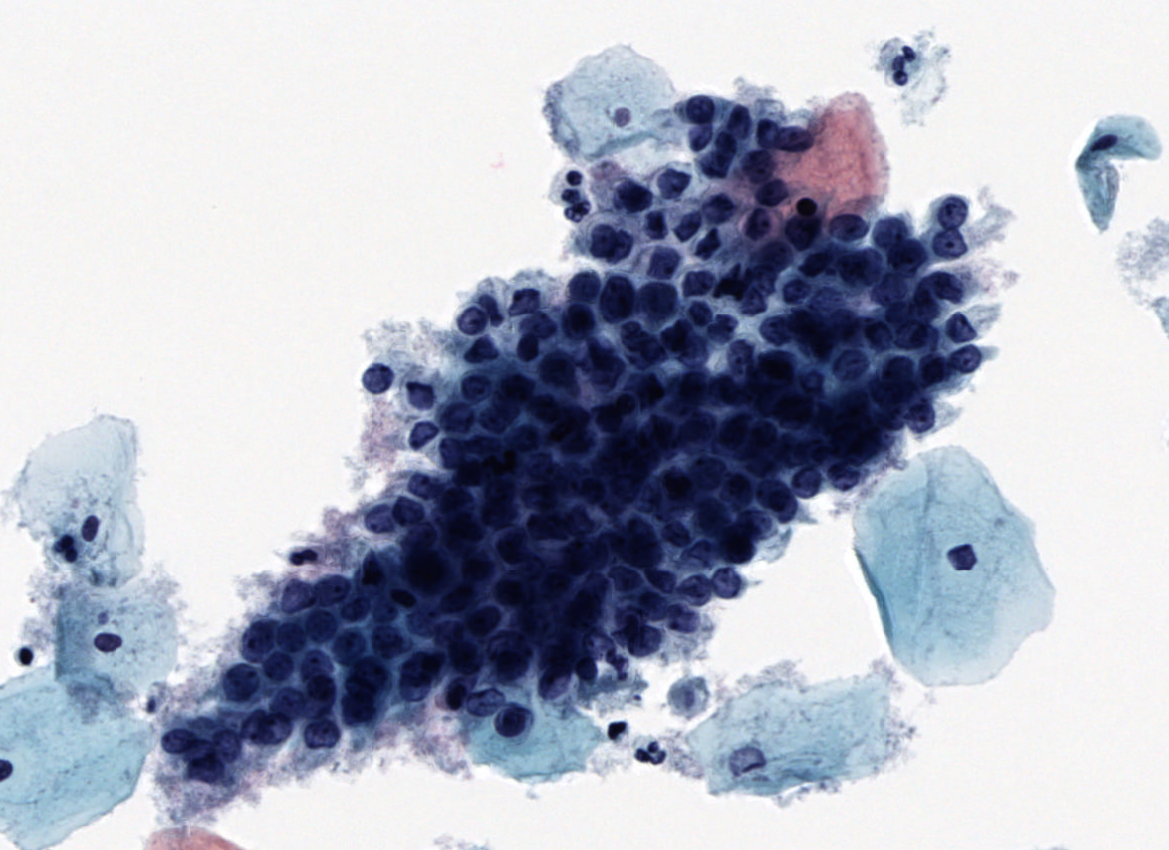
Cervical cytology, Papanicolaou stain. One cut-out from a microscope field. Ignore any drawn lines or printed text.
Interpretation: endocervical cell(s).